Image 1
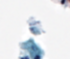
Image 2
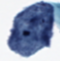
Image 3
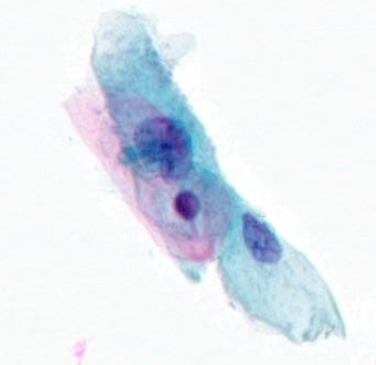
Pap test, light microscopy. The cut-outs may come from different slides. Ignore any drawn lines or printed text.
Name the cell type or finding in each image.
Image 1: Trichomonas vaginalis
Image 2: Gardnerella vaginalis
Image 3: low-grade squamous intraepithelial lesion (LSIL)